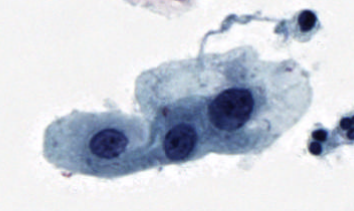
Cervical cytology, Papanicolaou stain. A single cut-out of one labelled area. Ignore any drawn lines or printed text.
Squamous metaplasia.